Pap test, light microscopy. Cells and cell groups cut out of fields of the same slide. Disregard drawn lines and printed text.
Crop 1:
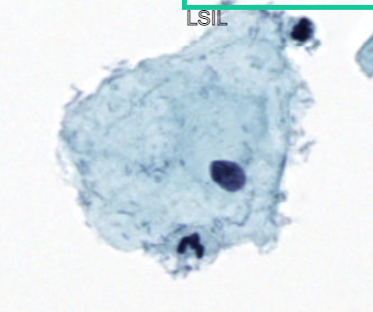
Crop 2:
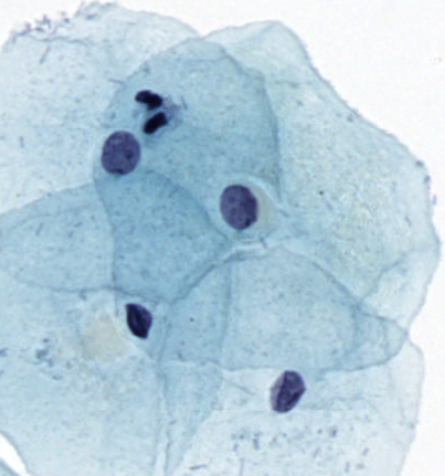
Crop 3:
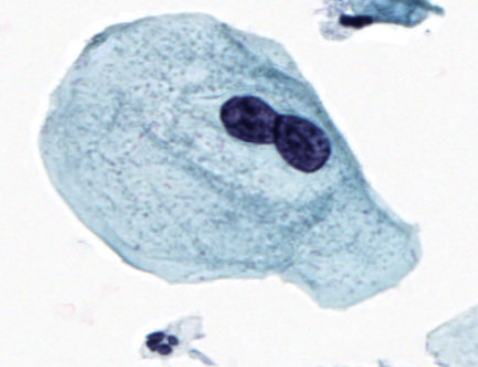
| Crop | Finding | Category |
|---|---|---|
| 1 | superficial squamous cell(s) | normal cellular component |
| 2 | intermediate squamous cell(s) | normal cellular component |
| 3 | atypical squamous cells of undetermined significance (ASC-US) | epithelial cell abnormality, squamous |